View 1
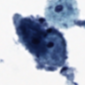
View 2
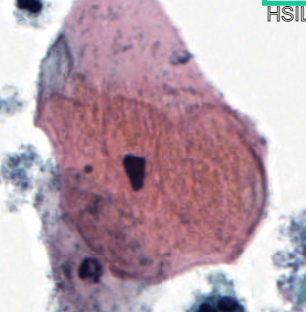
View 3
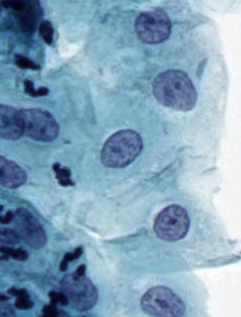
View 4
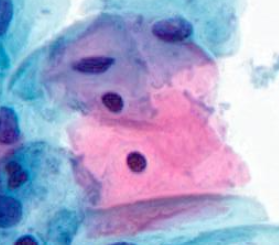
Papanicolaou-stained cervical cytology.
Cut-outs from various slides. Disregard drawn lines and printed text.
View 1: shift in flora suggestive of bacterial vaginosis
View 2: superficial squamous cell(s)
View 3: intermediate squamous cell(s)
View 4: superficial squamous cell(s)